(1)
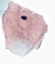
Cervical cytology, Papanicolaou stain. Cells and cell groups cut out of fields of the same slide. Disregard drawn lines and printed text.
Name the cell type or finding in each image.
The finding here is superficial squamous cell(s).
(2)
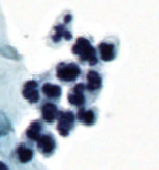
Neutrophil(s).
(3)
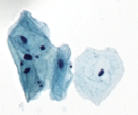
Intermediate squamous cell(s).